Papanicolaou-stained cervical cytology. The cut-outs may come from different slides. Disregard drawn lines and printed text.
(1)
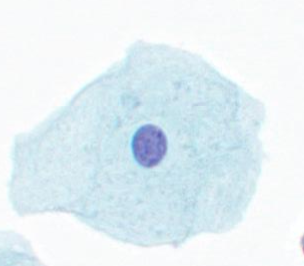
Interpretation: intermediate squamous cell(s).
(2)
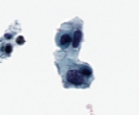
ASC-H.
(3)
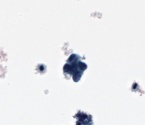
Seen here: atypical glandular cells, NOS (category: epithelial cell abnormality, glandular).